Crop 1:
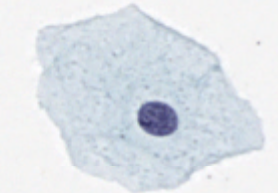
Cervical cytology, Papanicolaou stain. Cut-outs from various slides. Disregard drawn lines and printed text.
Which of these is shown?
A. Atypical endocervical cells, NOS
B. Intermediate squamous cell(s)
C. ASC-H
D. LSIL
B. Intermediate squamous cell(s)
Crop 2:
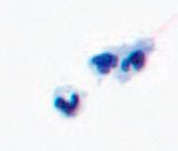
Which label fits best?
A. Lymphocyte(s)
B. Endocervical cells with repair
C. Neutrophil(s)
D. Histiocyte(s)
C. Neutrophil(s)
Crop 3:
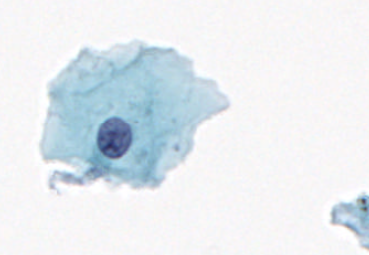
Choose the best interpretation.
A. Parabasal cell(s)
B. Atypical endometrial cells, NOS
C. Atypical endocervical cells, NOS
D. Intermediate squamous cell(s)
D. Intermediate squamous cell(s)